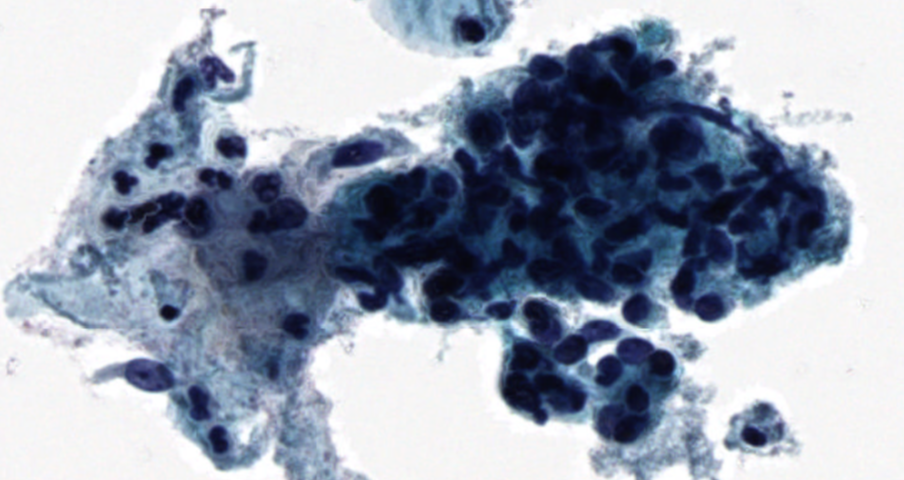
Pap test, light microscopy.
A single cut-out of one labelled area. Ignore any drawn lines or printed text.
Finding: endocervical cell(s)
Category: normal cellular component